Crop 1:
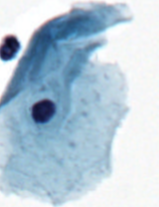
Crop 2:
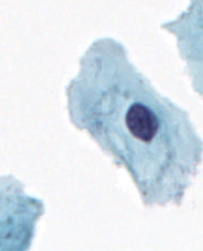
Gynecologic cytology (Pap test).
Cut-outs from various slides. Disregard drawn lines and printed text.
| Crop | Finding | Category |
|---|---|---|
| 1 | superficial squamous cell(s) | normal cellular component |
| 2 | intermediate squamous cell(s) | normal cellular component |